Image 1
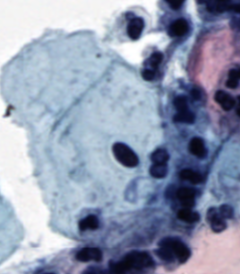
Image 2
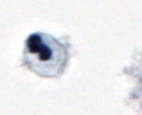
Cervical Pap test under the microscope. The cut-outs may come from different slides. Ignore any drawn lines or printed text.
Image 1: superficial squamous cell(s)
Image 2: neutrophil(s)